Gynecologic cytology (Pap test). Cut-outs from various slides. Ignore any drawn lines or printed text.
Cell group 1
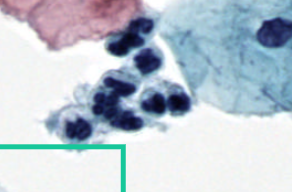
The finding here is neutrophil(s).
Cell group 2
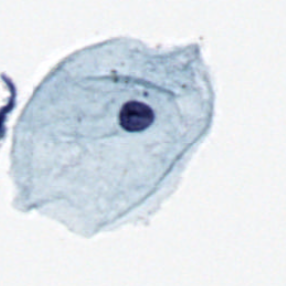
Intermediate squamous cell(s). Category: normal cellular component.
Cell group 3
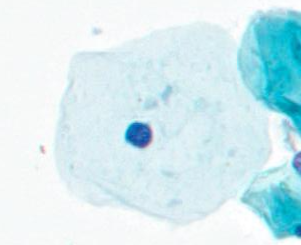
The finding here is superficial squamous cell(s).
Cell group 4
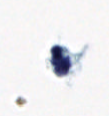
This shows neutrophil(s).